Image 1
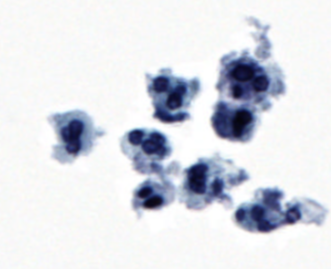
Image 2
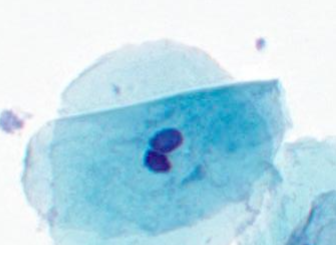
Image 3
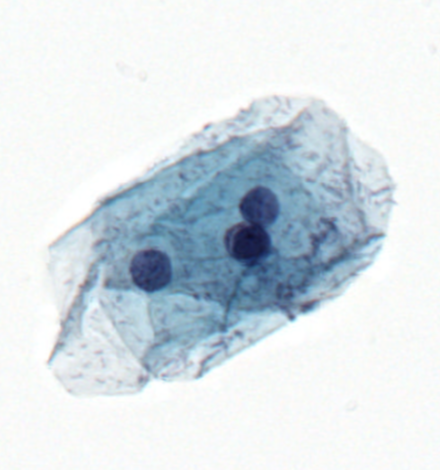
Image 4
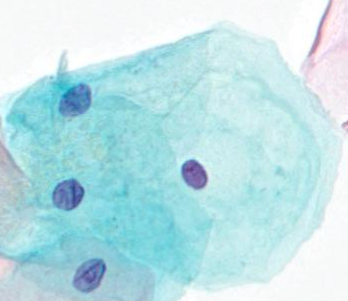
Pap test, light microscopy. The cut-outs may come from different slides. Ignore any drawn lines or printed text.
Image 1: neutrophil(s)
Image 2: intermediate squamous cell(s)
Image 3: intermediate squamous cell(s)
Image 4: intermediate squamous cell(s)